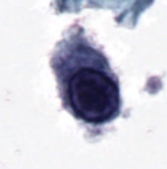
Gynecologic cytology (Pap test).
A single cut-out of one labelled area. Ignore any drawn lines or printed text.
This shows squamous metaplasia.